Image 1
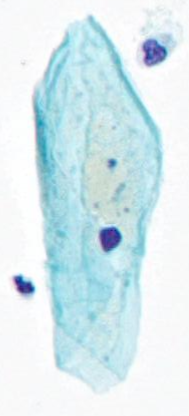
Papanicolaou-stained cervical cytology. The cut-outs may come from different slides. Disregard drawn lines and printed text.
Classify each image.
Interpretation: superficial squamous cell(s).
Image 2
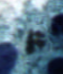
This shows polymorphonuclear neutrophil(s).
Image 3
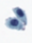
Interpretation: squamous metaplasia.